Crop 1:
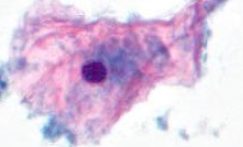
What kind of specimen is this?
Pap test, light microscopy.
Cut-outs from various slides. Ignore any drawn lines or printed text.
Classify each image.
This shows superficial squamous cell(s).
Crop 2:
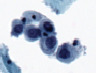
The finding here is HSIL.
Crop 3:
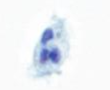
Read as neutrophil(s).
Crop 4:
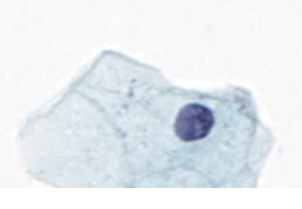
Interpretation: intermediate squamous cell(s).